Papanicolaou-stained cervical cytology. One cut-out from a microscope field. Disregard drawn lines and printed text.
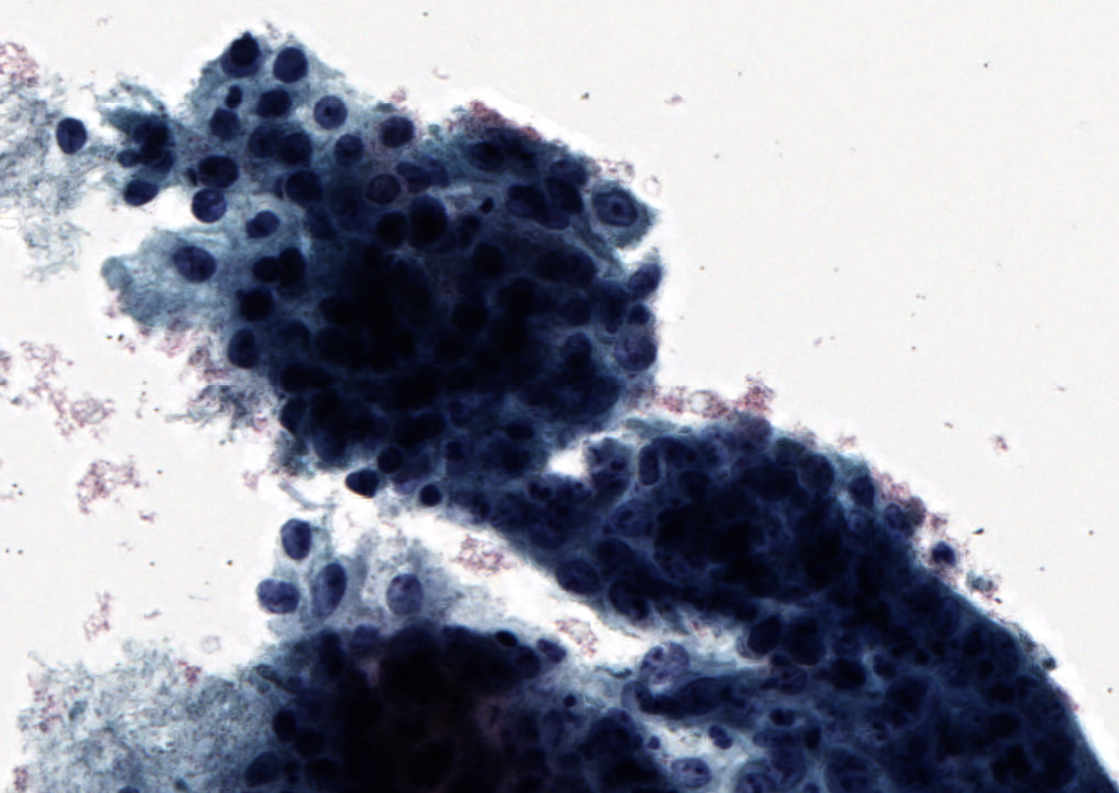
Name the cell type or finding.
Endometrial adenocarcinoma.